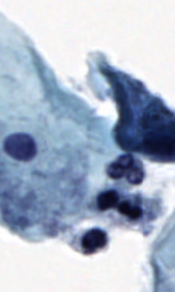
Papanicolaou-stained cervical cytology.
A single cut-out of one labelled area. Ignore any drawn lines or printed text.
Superficial squamous cell(s). Category: normal cellular component.